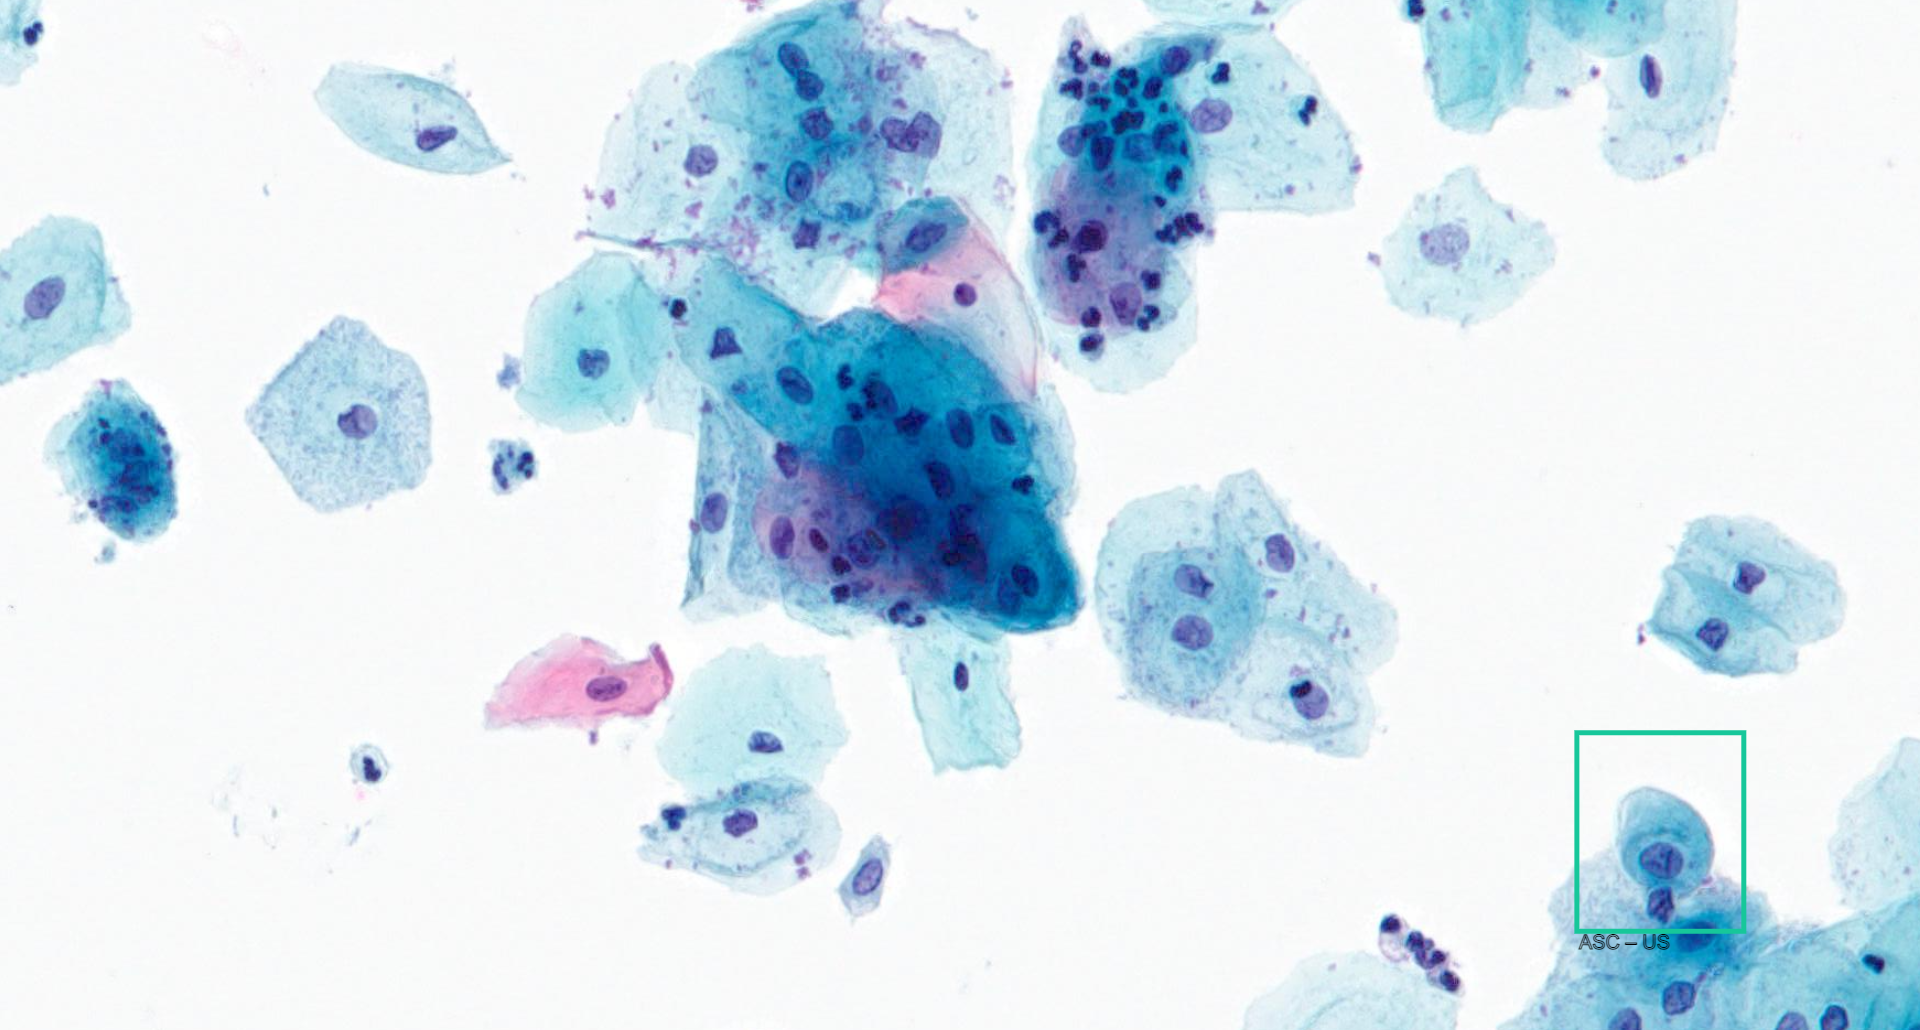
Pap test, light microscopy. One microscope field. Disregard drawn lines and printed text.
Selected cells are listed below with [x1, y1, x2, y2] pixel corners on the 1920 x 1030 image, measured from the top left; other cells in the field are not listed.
1. Gardnerella vaginalis: [239, 301, 456, 535]
2. Superficial squamous cell(s): [654, 768, 842, 898]
3. Squamous metaplasia: [698, 321, 1082, 635]
4. Gardnerella vaginalis: [704, 27, 987, 248]
5. Gardnerella vaginalis: [1107, 485, 1382, 760]
6. Atypical squamous cells, cannot exclude HSIL (ASC-H): [1577, 733, 1744, 931]
7. Squamous metaplasia: [1605, 772, 1741, 916]
8. Superficial squamous cell(s): [1645, 506, 1840, 689]